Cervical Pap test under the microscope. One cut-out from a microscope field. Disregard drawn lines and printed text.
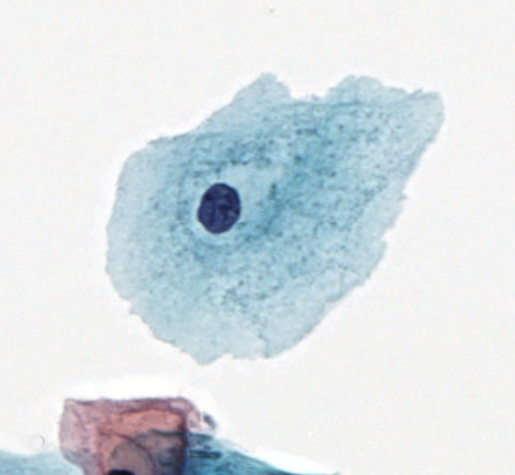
Finding: intermediate squamous cell(s)
Category: normal cellular component